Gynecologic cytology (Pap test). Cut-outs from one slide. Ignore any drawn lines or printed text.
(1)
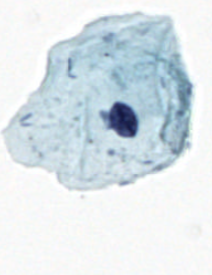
The finding here is intermediate squamous cell(s).
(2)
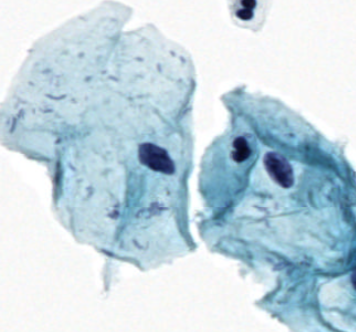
The finding here is superficial squamous cell(s).
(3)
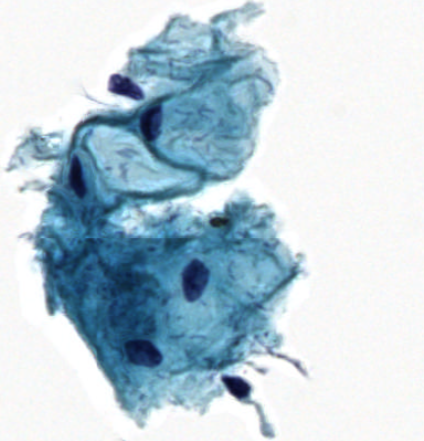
This shows intermediate squamous cell(s).
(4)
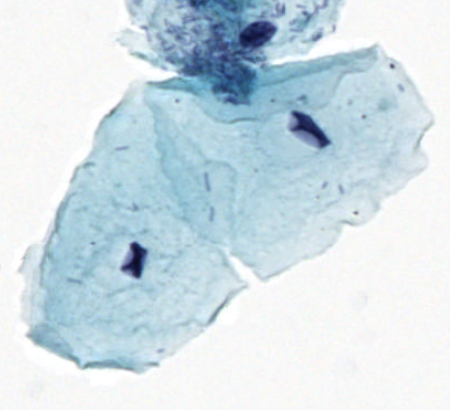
Interpretation: superficial squamous cell(s).